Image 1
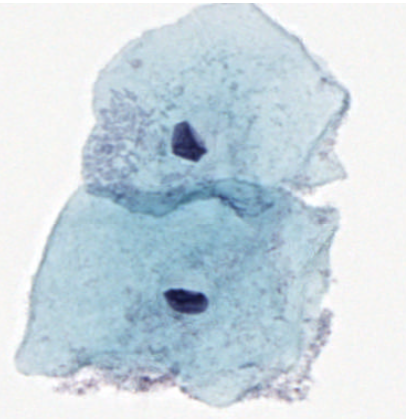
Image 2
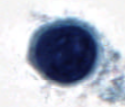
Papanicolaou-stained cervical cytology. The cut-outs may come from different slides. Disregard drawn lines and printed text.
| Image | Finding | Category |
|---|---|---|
| 1 | intermediate squamous cell(s) | normal cellular component |
| 2 | atypical squamous cells, cannot exclude HSIL (ASC-H) | epithelial cell abnormality, squamous |